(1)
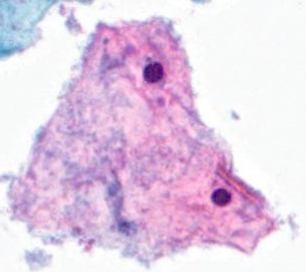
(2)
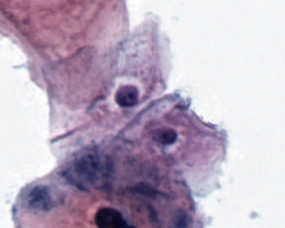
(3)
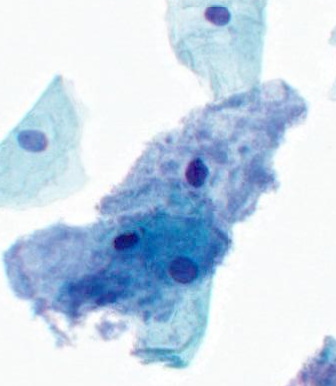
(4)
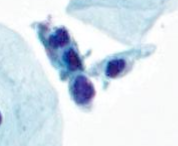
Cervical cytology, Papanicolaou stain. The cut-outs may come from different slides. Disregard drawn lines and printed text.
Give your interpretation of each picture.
Image 1: Gardnerella vaginalis
Image 2: squamous cell(s) with a perinuclear halo
Image 3: Gardnerella vaginalis
Image 4: histiocyte(s)